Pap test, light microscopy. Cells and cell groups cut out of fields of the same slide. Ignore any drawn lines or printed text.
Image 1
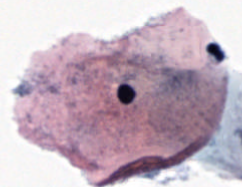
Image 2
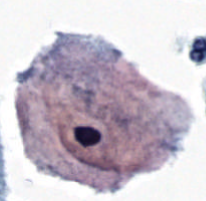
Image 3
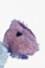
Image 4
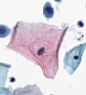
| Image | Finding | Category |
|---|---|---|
| 1 | superficial squamous cell(s) | normal cellular component |
| 2 | superficial squamous cell(s) | normal cellular component |
| 3 | superficial squamous cell(s) | normal cellular component |
| 4 | superficial squamous cell(s) | normal cellular component |